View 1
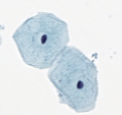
Pap test, light microscopy.
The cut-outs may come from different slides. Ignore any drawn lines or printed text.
The finding here is intermediate squamous cell(s).
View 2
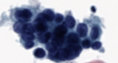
This shows endometrial cells.
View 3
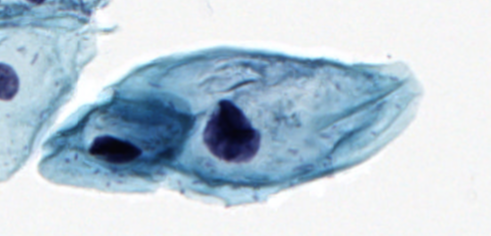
This shows ASC-US.
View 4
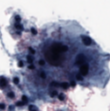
Interpretation: Gardnerella vaginalis.
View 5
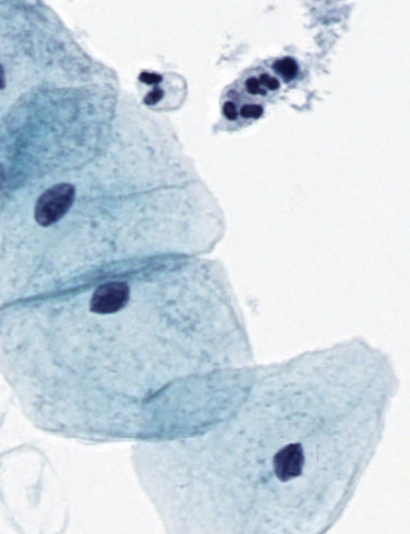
Interpretation: intermediate squamous cell(s).
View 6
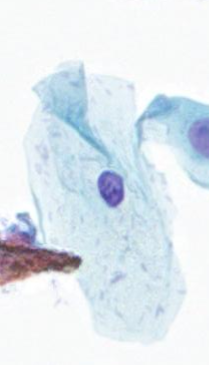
Seen here: ASC-US (category: epithelial cell abnormality, squamous).
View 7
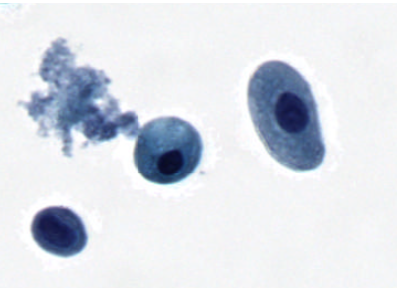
Parabasal cell(s).
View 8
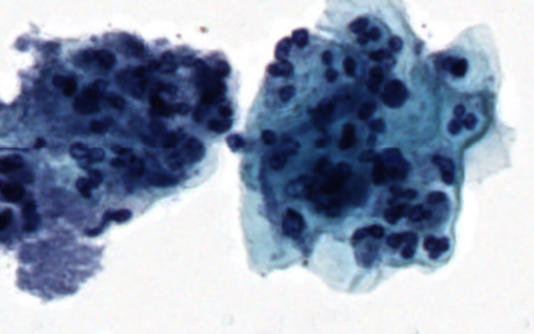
This shows neutrophil(s).